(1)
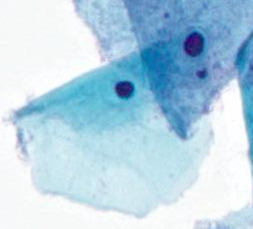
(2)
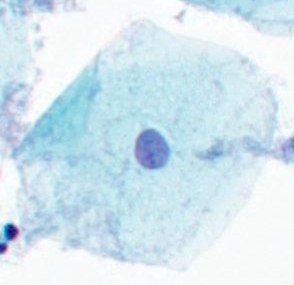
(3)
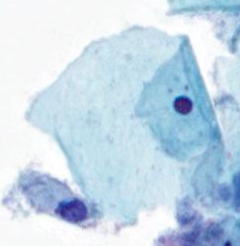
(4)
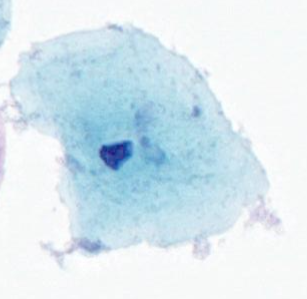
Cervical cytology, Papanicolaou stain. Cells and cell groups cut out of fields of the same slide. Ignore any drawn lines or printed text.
Image 1: Gardnerella vaginalis (shift in flora suggestive of bacterial vaginosis)
Image 2: intermediate squamous cell(s)
Image 3: superficial squamous cell(s)
Image 4: intermediate squamous cell(s)